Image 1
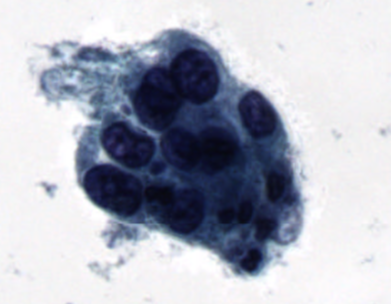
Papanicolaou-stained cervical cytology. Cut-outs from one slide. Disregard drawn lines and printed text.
This shows adenocarcinoma in situ (AIS).
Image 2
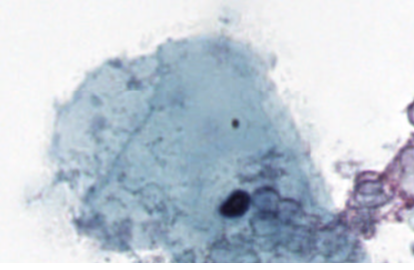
Superficial squamous cell(s).
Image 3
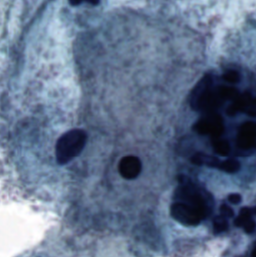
The finding here is superficial squamous cell(s).
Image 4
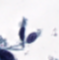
This shows endocervical glandular cell(s).
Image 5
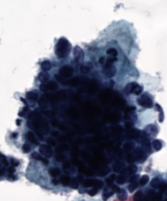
Adenocarcinoma in situ (AIS).
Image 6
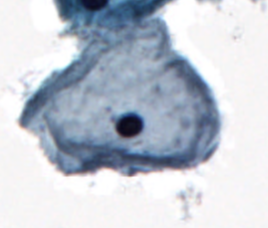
Seen here: superficial squamous cell(s) (category: normal cellular component).
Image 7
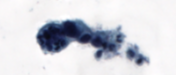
Adenocarcinoma in situ (AIS).
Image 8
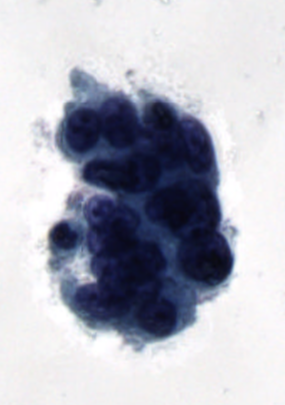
Seen here: endocervical glandular cell(s) (category: normal cellular component).